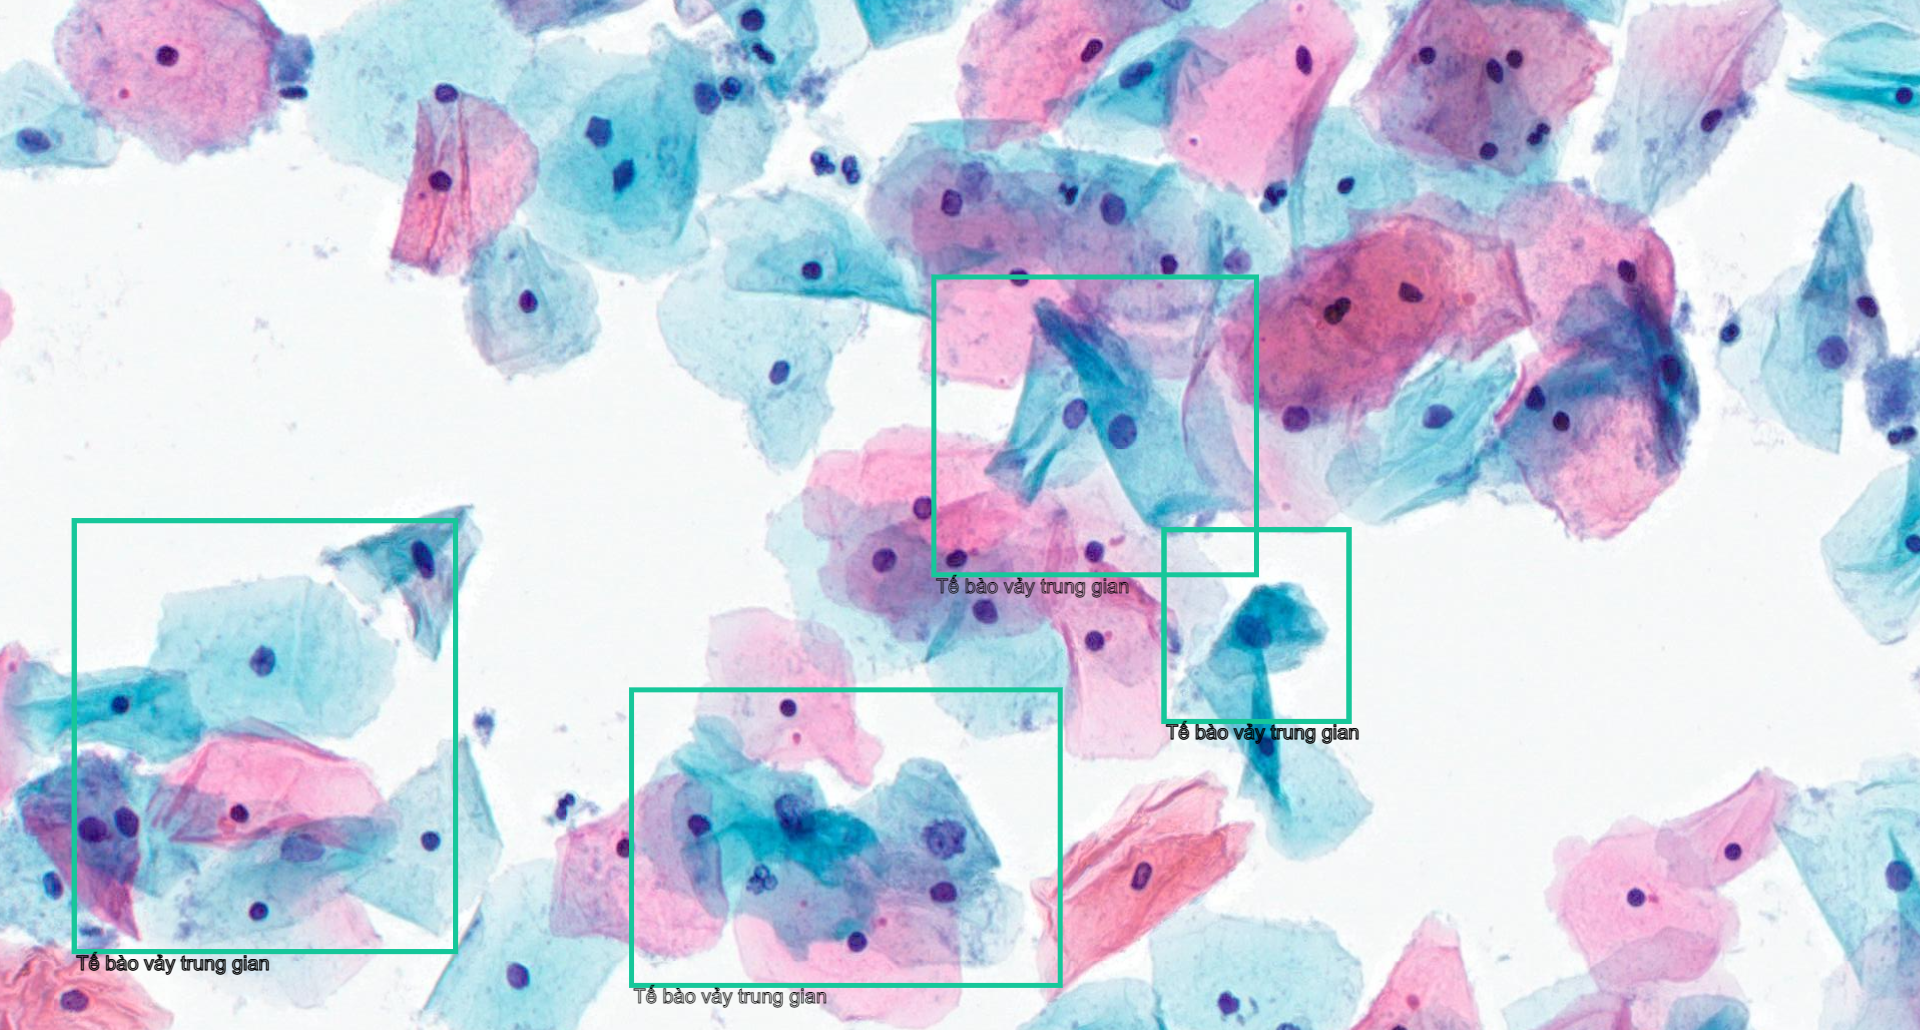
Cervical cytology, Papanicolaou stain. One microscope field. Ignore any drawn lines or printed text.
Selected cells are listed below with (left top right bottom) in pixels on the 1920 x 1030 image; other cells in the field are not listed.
1. Superficial squamous cell(s): (284 4 927 482)
2. Superficial squamous cell(s): (1006 762 1290 1006)
3. Intermediate squamous cell(s): (1164 530 1349 721)
4. Superficial squamous cell(s): (1489 737 1825 1022)
5. Intermediate squamous cell(s): (1715 173 1884 469)